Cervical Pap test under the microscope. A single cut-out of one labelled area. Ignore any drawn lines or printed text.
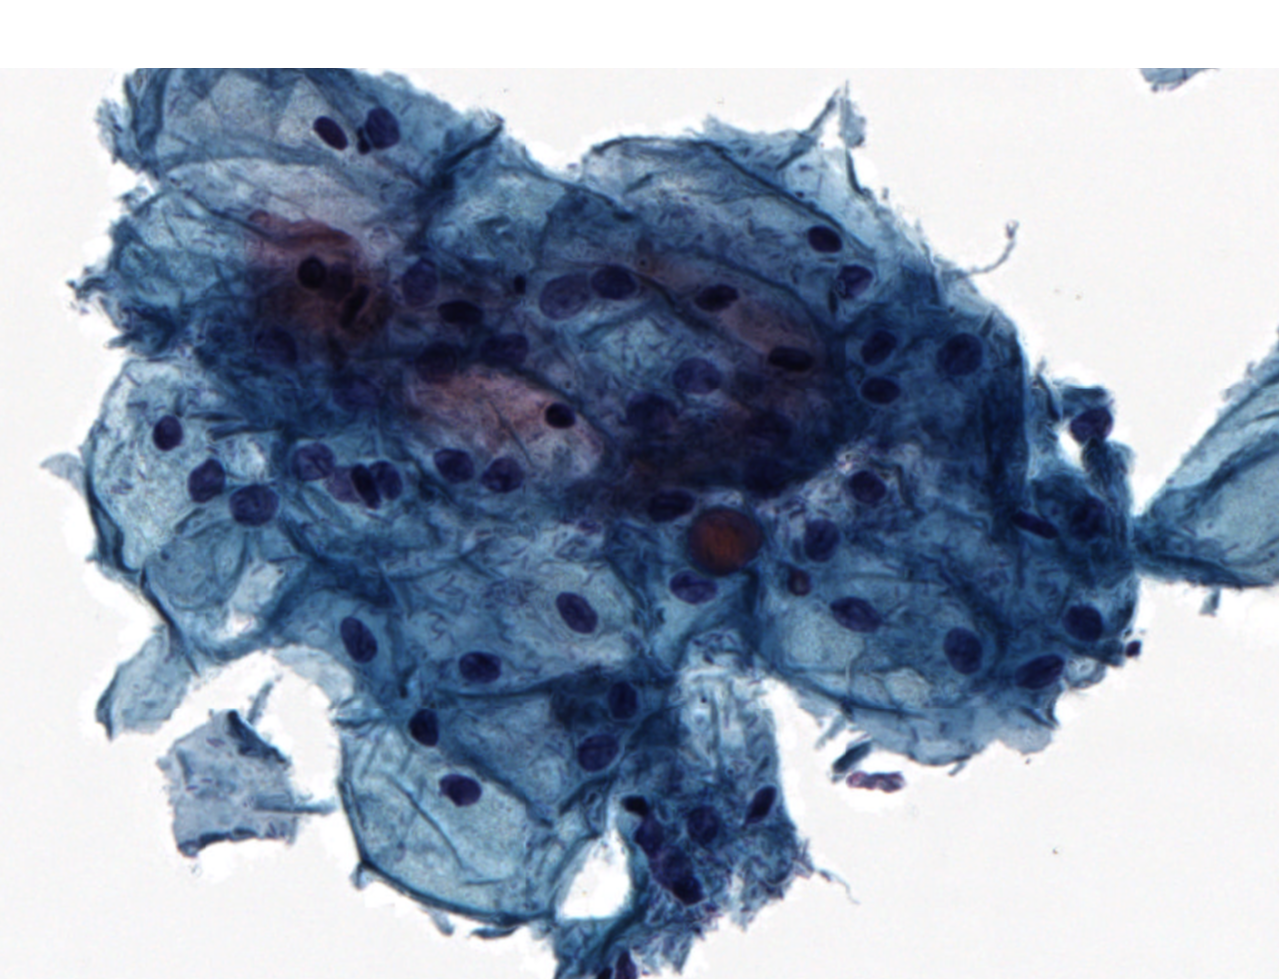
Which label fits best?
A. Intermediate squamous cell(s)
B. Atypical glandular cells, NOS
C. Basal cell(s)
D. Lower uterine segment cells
A. Intermediate squamous cell(s)